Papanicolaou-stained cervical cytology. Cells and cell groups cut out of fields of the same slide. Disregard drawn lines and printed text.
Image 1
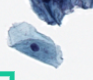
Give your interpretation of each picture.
Interpretation: intermediate squamous cell(s).
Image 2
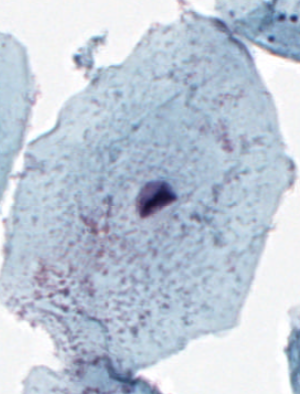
Read as intermediate squamous cell(s).
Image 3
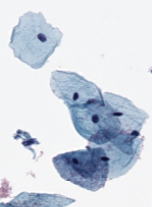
The finding here is intermediate squamous cell(s).
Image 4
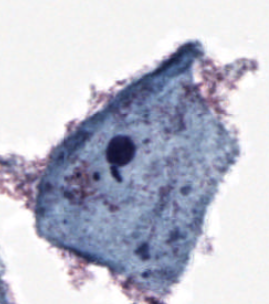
Shift in flora suggestive of bacterial vaginosis.
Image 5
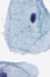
Interpretation: intermediate squamous cell(s).